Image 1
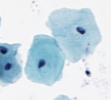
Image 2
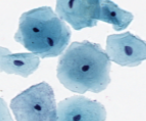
Gynecologic cytology (Pap test).
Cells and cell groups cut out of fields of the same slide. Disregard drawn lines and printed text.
{"image_1": "intermediate squamous cell(s)", "image_2": "intermediate squamous cell(s)"}